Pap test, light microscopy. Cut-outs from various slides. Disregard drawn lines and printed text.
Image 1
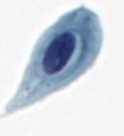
{"finding": "squamous metaplasia", "category": "non-neoplastic finding"}
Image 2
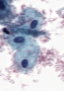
{"finding": "squamous metaplasia", "category": "non-neoplastic finding"}
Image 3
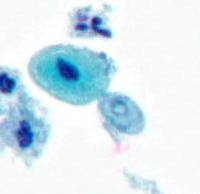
{"finding": "squamous metaplasia", "category": "non-neoplastic finding"}
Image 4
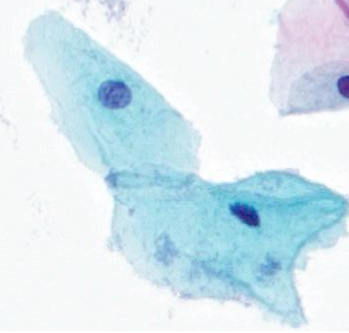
{"finding": "intermediate squamous cell(s)", "category": "normal cellular component"}
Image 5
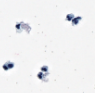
{"finding": "neutrophil(s)"}
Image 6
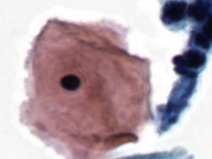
{"finding": "superficial squamous cell(s)", "category": "normal cellular component"}
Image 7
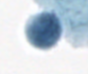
{"finding": "Trichomonas vaginalis", "category": "organism"}
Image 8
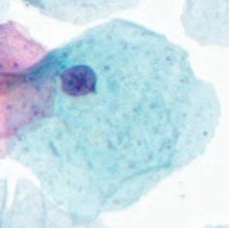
{"finding": "intermediate squamous cell(s)", "category": "normal cellular component"}